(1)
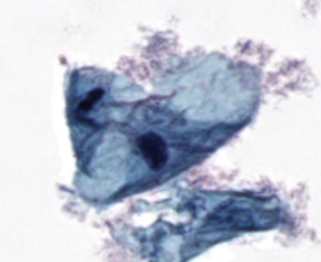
Papanicolaou-stained cervical cytology.
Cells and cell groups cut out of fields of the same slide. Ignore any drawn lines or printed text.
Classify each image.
Read as intermediate squamous cell(s).
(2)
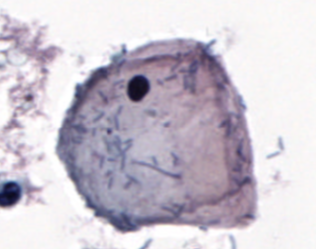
Read as superficial squamous cell(s).
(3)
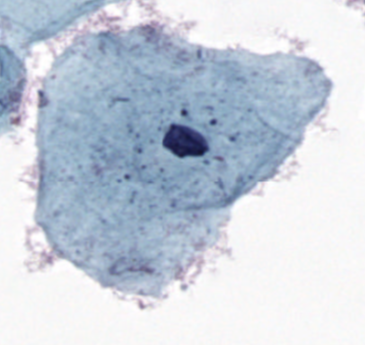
Seen here: intermediate squamous cell(s) (category: normal cellular component).
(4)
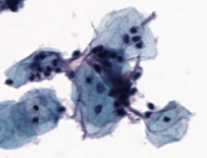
Interpretation: intermediate squamous cell(s).
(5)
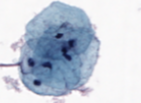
This shows intermediate squamous cell(s).